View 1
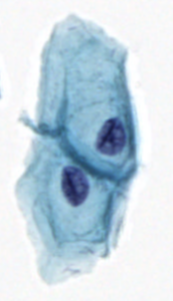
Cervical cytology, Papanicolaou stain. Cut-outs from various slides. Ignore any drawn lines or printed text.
This shows intermediate squamous cell(s).
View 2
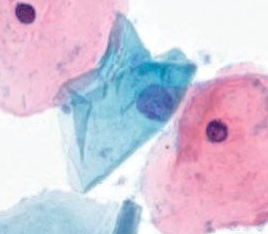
Superficial squamous cell(s).
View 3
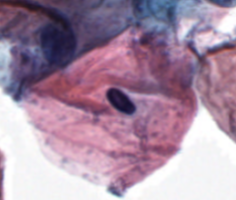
This shows superficial squamous cell(s).
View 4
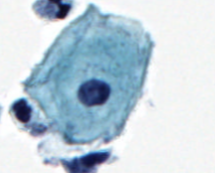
Intermediate squamous cell(s).
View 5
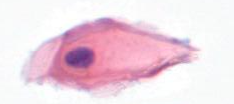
Seen here: superficial squamous cell(s) (category: normal cellular component).